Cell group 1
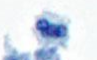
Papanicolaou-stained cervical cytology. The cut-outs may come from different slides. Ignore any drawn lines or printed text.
{"finding": "neutrophil(s)"}
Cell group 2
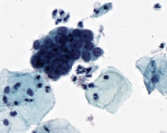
{"finding": "adenocarcinoma, NOS", "category": "epithelial cell abnormality, glandular"}
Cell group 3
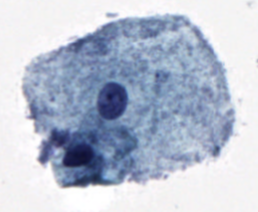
{"finding": "intermediate squamous cell(s)", "category": "normal cellular component"}
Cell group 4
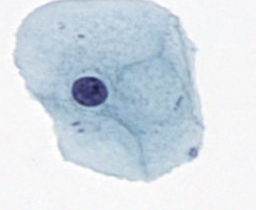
{"finding": "intermediate squamous cell(s)", "category": "normal cellular component"}